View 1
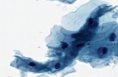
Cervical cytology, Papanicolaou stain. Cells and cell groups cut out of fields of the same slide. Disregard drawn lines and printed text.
Interpretation: intermediate squamous cell(s).
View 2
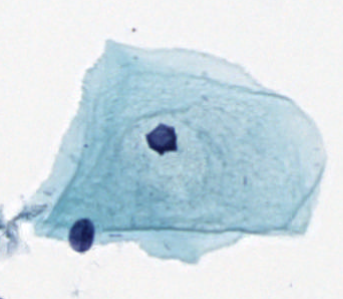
This shows intermediate squamous cell(s).
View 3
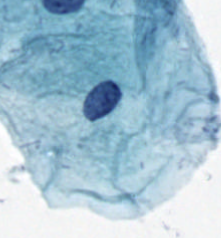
The finding here is intermediate squamous cell(s).
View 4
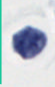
This shows lymphocyte(s).
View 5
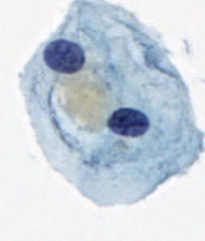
This shows intermediate squamous cell(s).